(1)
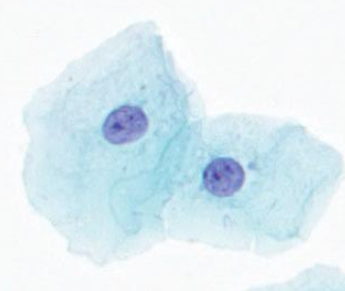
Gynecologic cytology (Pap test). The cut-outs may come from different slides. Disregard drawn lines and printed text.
{"finding": "intermediate squamous cell(s)", "category": "normal cellular component"}
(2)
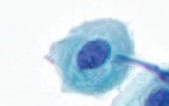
{"finding": "squamous metaplasia", "category": "non-neoplastic finding"}
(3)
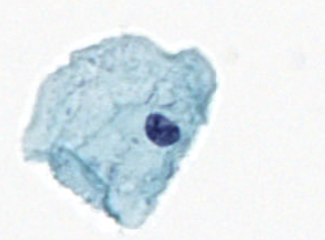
{"finding": "intermediate squamous cell(s)", "category": "normal cellular component"}
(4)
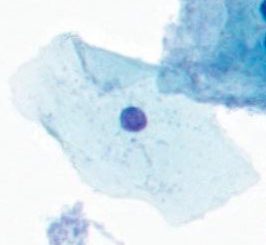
{"finding": "intermediate squamous cell(s)", "category": "normal cellular component"}
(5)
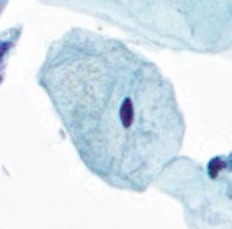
{"finding": "superficial squamous cell(s)", "category": "normal cellular component"}
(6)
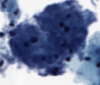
{"finding": "Gardnerella vaginalis", "category": "organism"}